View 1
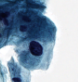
Cervical cytology, Papanicolaou stain.
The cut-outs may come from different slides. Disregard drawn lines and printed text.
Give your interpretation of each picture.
The finding here is LSIL.
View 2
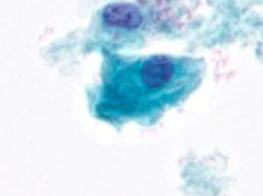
Atypical squamous cells, cannot exclude HSIL (ASC-H). Category: epithelial cell abnormality, squamous.
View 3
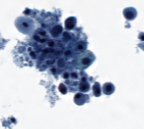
Parabasal cell(s).
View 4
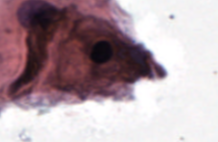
Seen here: superficial squamous cell(s) (category: normal cellular component).
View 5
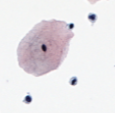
Superficial squamous cell(s). Category: normal cellular component.
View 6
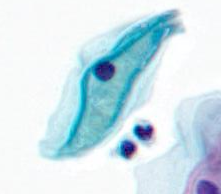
Superficial squamous cell(s). Category: normal cellular component.
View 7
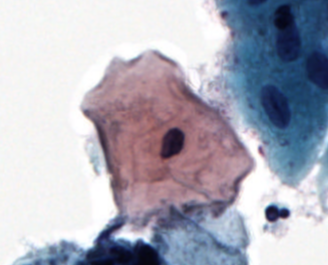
The finding here is superficial squamous cell(s).
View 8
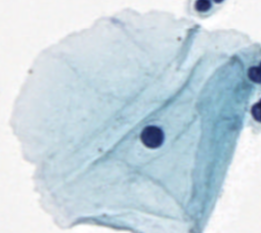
Read as superficial squamous cell(s).